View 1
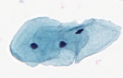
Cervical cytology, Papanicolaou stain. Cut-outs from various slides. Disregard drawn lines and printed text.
The finding here is superficial squamous cell(s).
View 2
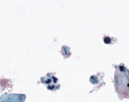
Seen here: Trichomonas vaginalis (category: organism).
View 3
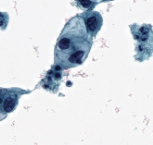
Seen here: LSIL (category: epithelial cell abnormality, squamous).
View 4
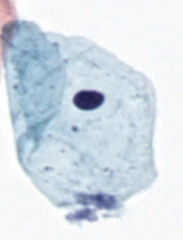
This shows superficial squamous cell(s).
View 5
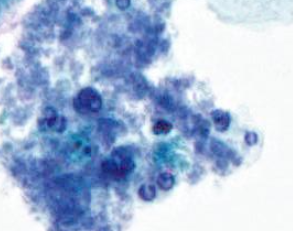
Gardnerella vaginalis. Category: organism.